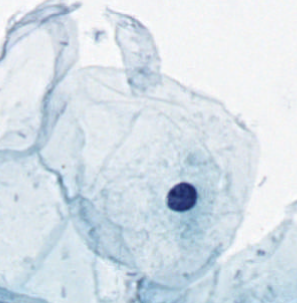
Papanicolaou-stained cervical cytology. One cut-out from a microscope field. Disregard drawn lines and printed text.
Intermediate squamous cell(s).